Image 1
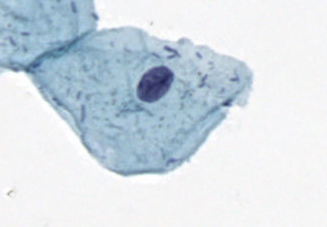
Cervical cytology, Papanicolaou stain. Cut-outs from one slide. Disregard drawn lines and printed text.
The finding here is intermediate squamous cell(s).
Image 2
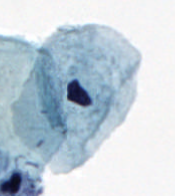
The finding here is superficial squamous cell(s).